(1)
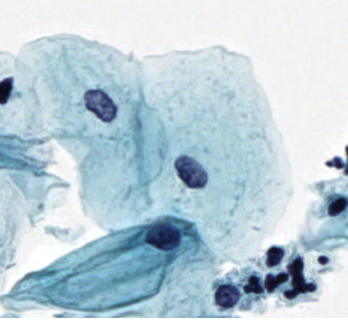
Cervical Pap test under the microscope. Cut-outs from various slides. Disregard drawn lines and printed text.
Finding: intermediate squamous cell(s)
Category: normal cellular component
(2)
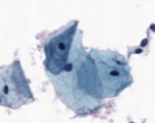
Finding: intermediate squamous cell(s)
Category: normal cellular component